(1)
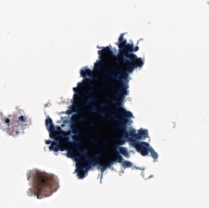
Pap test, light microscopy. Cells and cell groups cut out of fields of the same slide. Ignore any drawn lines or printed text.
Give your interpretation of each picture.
Interpretation: adenocarcinoma, NOS.
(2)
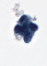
Atypical glandular cells, not otherwise specified (AGC-NOS). Category: epithelial cell abnormality, glandular.